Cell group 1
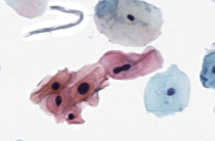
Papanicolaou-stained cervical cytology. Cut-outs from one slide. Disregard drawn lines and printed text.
Seen here: ASC-US (category: epithelial cell abnormality, squamous).
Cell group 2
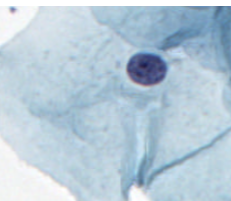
Interpretation: intermediate squamous cell(s).
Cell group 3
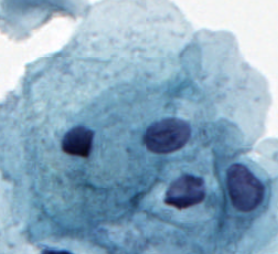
Intermediate squamous cell(s). Category: normal cellular component.
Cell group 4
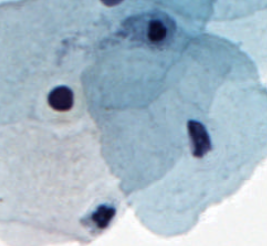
Intermediate squamous cell(s). Category: normal cellular component.
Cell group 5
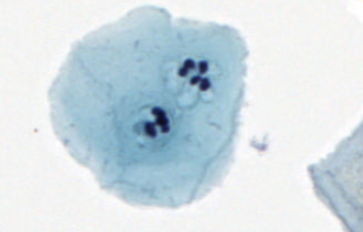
Seen here: superficial squamous cell(s) (category: normal cellular component).
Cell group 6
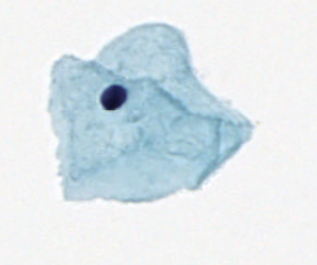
Superficial squamous cell(s). Category: normal cellular component.